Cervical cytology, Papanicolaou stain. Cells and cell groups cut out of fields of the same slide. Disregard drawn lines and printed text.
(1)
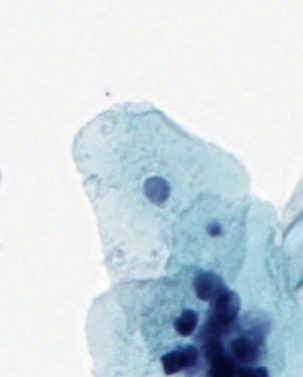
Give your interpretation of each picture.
Intermediate squamous cell(s). Category: normal cellular component.
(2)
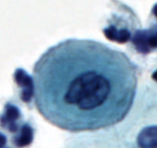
Seen here: parabasal cell(s) (category: normal cellular component).
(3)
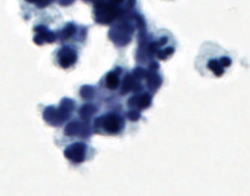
This shows polymorphonuclear neutrophil(s).
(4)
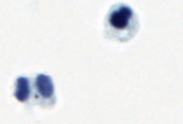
The finding here is polymorphonuclear neutrophil(s).